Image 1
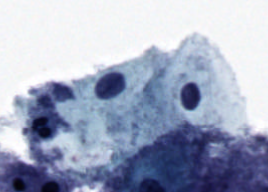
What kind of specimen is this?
Cervical Pap test under the microscope.
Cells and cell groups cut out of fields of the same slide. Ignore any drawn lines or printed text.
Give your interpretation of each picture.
Shift in flora suggestive of bacterial vaginosis. Category: organism.
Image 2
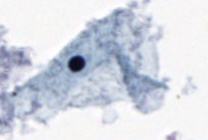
Read as intermediate squamous cell(s).
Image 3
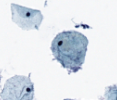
Read as shift in flora suggestive of bacterial vaginosis.
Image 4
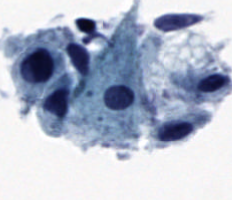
Squamous cell(s) with repair.